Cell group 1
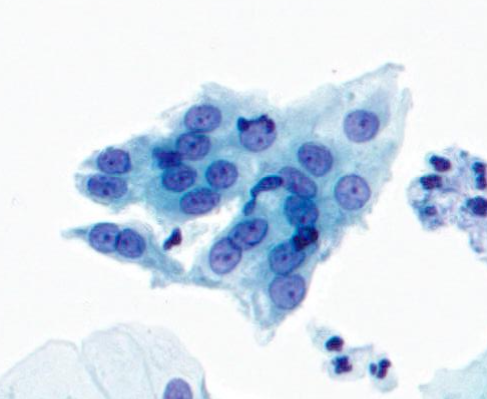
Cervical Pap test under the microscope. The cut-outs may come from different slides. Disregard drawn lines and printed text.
Endocervical cells with repair. Category: non-neoplastic finding.
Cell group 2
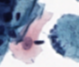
The finding here is keratotic change.
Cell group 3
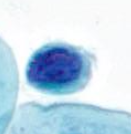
High-grade squamous intraepithelial lesion (HSIL).
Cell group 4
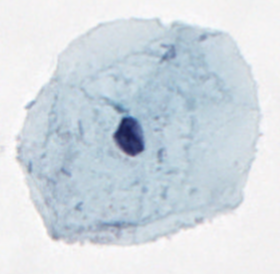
Intermediate squamous cell(s). Category: normal cellular component.
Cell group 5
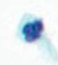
The finding here is neutrophil(s).
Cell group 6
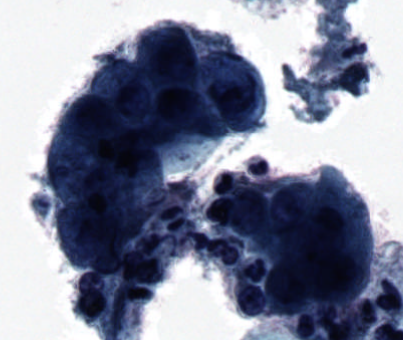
Interpretation: endocervical cells with repair.
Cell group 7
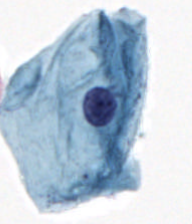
Seen here: intermediate squamous cell(s) (category: normal cellular component).
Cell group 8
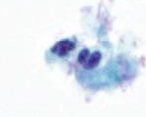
Read as neutrophil(s).